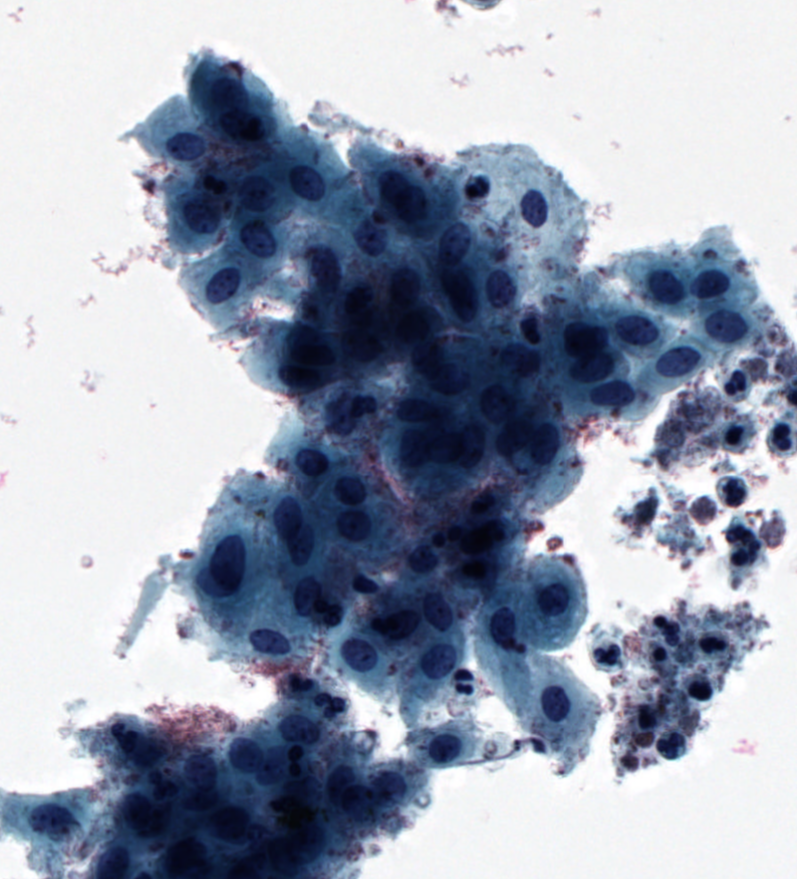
Cervical Pap test under the microscope.
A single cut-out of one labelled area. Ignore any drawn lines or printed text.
This shows parabasal cell(s).